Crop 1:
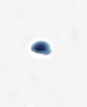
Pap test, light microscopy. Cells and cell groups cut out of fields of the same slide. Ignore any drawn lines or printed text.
{"finding": "basal cell(s)", "category": "normal cellular component"}
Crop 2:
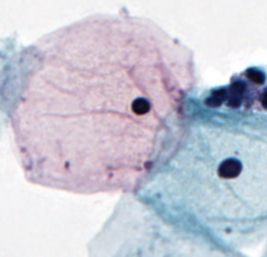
{"finding": "superficial squamous cell(s)", "category": "normal cellular component"}
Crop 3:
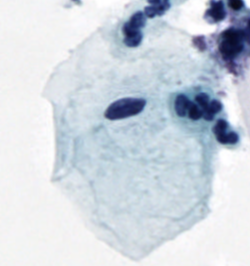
{"finding": "superficial squamous cell(s)", "category": "normal cellular component"}
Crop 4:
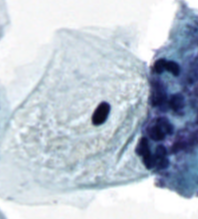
{"finding": "superficial squamous cell(s)", "category": "normal cellular component"}
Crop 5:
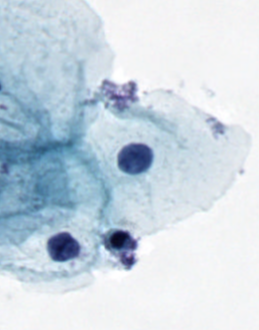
{"finding": "intermediate squamous cell(s)", "category": "normal cellular component"}